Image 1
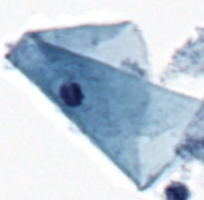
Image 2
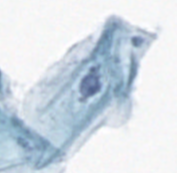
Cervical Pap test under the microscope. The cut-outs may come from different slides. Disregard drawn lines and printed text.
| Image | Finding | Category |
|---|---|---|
| 1 | intermediate squamous cell(s) | normal cellular component |
| 2 | squamous cell(s) with a perinuclear halo | - |